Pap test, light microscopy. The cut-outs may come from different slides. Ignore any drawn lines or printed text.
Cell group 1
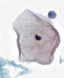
Finding: superficial squamous cell(s)
Category: normal cellular component
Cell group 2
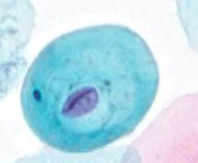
Finding: squamous metaplasia
Category: non-neoplastic finding
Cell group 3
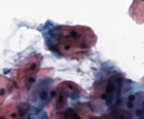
Finding: fungal organisms morphologically consistent with Candida spp.
Category: organism
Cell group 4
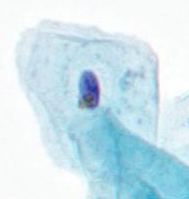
Finding: intermediate squamous cell(s)
Category: normal cellular component
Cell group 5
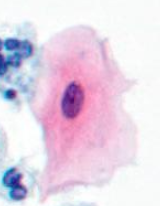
Finding: superficial squamous cell(s)
Category: normal cellular component
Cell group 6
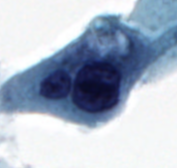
Finding: ASC-H
Category: epithelial cell abnormality, squamous
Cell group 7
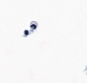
Finding: neutrophil(s)
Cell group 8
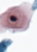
Finding: superficial squamous cell(s)
Category: normal cellular component